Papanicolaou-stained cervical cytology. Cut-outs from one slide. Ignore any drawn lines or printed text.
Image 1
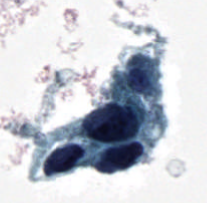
Finding: high-grade squamous intraepithelial lesion (HSIL)
Category: epithelial cell abnormality, squamous
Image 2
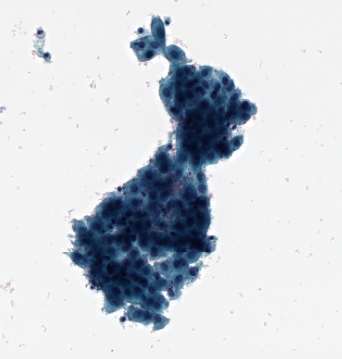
Finding: squamous metaplasia
Category: non-neoplastic finding